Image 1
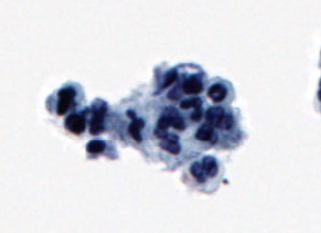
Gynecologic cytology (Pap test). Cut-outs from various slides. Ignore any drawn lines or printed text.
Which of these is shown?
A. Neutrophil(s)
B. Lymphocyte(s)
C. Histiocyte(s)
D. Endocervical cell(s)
A. Neutrophil(s)
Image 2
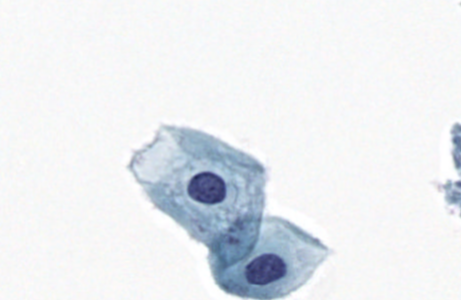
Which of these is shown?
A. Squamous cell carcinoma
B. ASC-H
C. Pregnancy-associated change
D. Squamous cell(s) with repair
D. Squamous cell(s) with repair